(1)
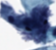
Papanicolaou-stained cervical cytology.
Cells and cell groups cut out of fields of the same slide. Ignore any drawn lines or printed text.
The finding here is Gardnerella vaginalis (shift in flora suggestive of bacterial vaginosis).
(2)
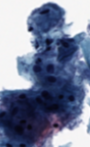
Interpretation: Gardnerella vaginalis (shift in flora suggestive of bacterial vaginosis).
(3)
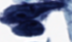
Read as Gardnerella vaginalis (shift in flora suggestive of bacterial vaginosis).
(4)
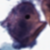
Gardnerella vaginalis (shift in flora suggestive of bacterial vaginosis). Category: organism.